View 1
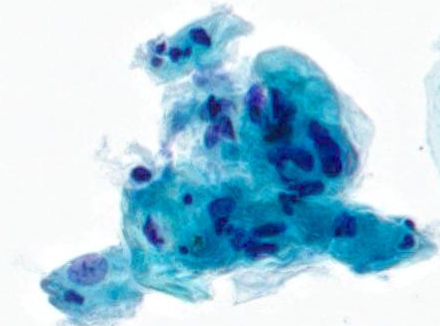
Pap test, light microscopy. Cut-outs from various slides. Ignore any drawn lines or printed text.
Finding: ASC-US
Category: epithelial cell abnormality, squamous
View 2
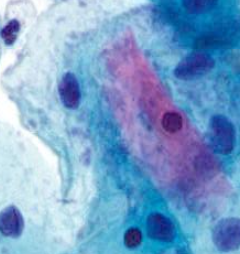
Finding: Gardnerella vaginalis (shift in flora suggestive of bacterial vaginosis)
Category: organism
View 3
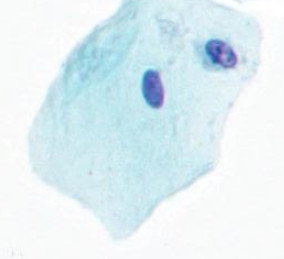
Finding: superficial squamous cell(s)
Category: normal cellular component
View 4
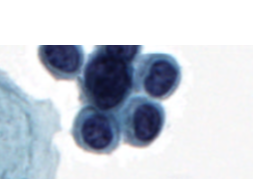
Finding: high-grade squamous intraepithelial lesion (HSIL)
Category: epithelial cell abnormality, squamous
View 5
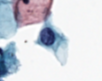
Finding: LSIL
Category: epithelial cell abnormality, squamous
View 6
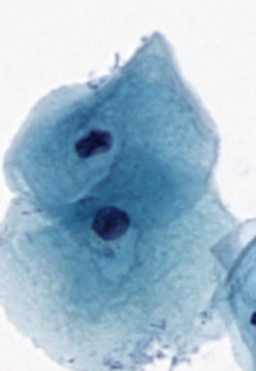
Finding: intermediate squamous cell(s)
Category: normal cellular component
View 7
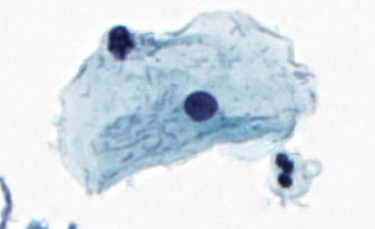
Finding: intermediate squamous cell(s)
Category: normal cellular component
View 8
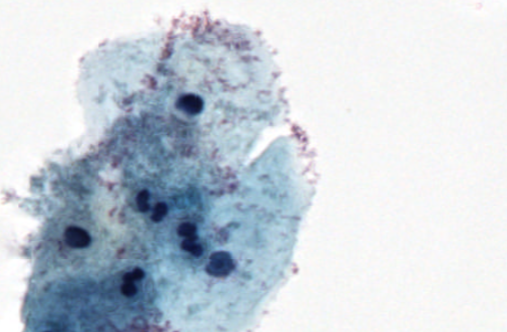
Finding: intermediate squamous cell(s)
Category: normal cellular component